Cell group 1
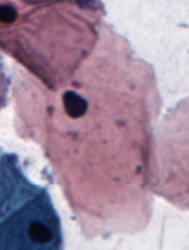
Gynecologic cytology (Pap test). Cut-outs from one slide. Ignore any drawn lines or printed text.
Interpretation: superficial squamous cell(s).
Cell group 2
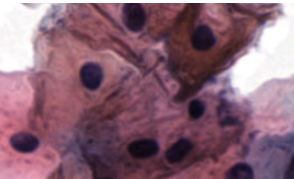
Superficial squamous cell(s).
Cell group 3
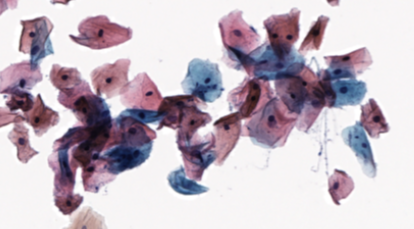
The finding here is Candida spp.
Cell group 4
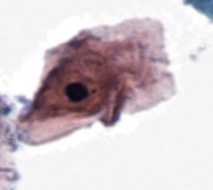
Seen here: superficial squamous cell(s) (category: normal cellular component).